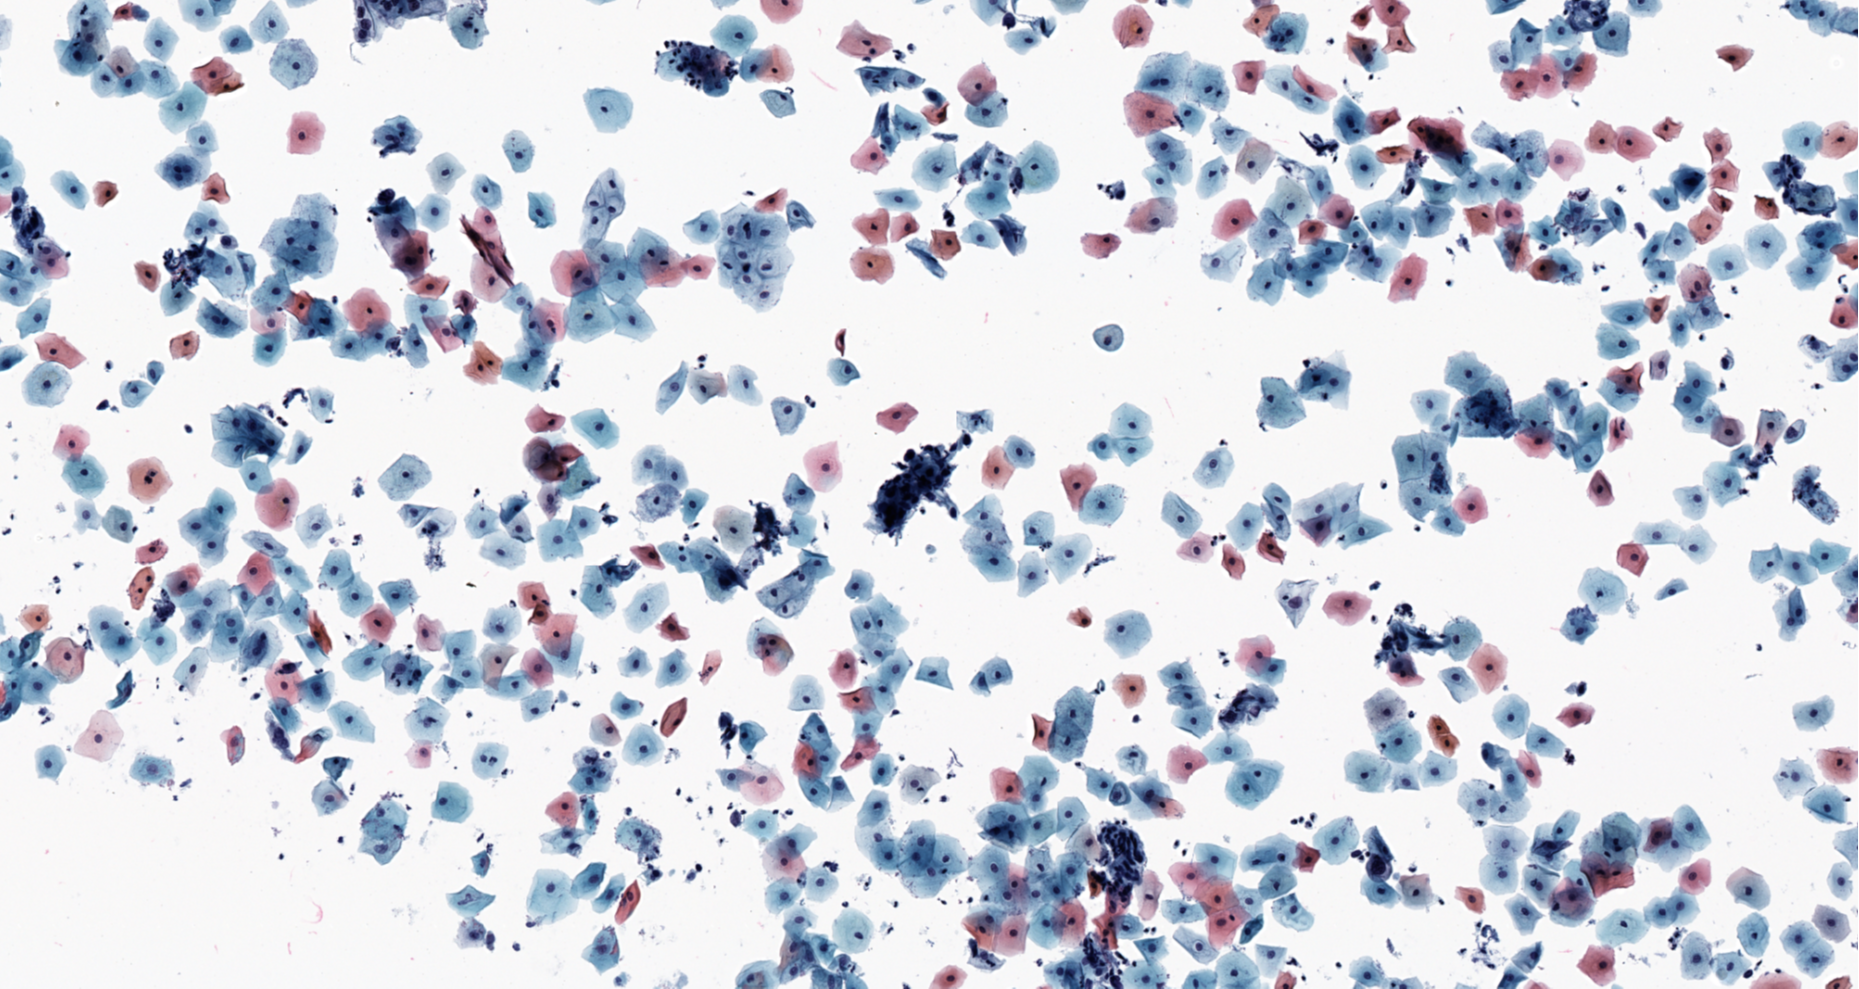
Cervical cytology, Papanicolaou stain.
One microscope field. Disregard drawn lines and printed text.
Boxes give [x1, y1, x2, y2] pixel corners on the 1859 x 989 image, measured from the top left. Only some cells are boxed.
Endocervical glandular cell(s) at [1368, 602, 1456, 665]